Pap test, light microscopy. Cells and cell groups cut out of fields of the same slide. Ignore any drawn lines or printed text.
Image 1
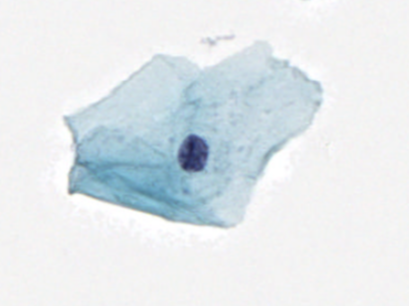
Finding: intermediate squamous cell(s)
Category: normal cellular component
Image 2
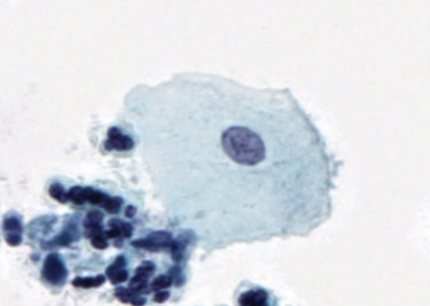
Finding: intermediate squamous cell(s)
Category: normal cellular component
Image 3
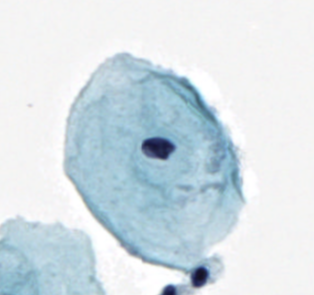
Finding: superficial squamous cell(s)
Category: normal cellular component